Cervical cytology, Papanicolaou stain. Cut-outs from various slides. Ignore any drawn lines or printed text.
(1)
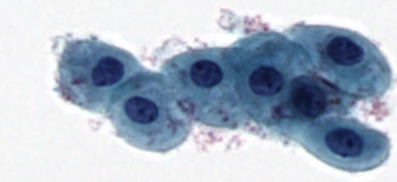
The finding here is parabasal cell(s).
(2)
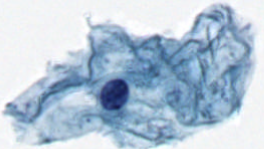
This shows intermediate squamous cell(s).
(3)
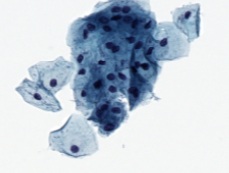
Seen here: intermediate squamous cell(s) (category: normal cellular component).
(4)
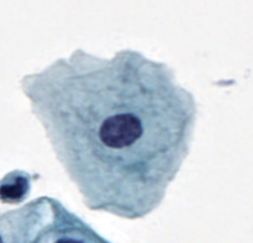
The finding here is intermediate squamous cell(s).
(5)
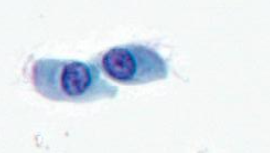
Read as squamous metaplasia.
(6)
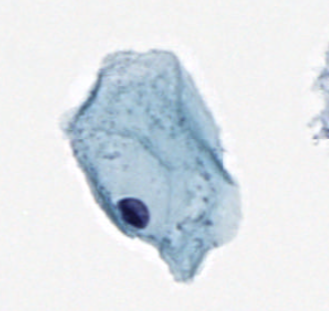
Read as intermediate squamous cell(s).
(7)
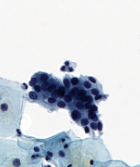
ASC-H.
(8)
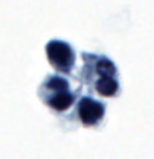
Interpretation: neutrophil(s).